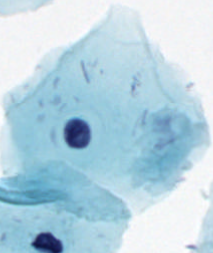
Cervical Pap test under the microscope.
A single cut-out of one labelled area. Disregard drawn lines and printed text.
Superficial squamous cell(s).